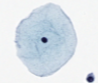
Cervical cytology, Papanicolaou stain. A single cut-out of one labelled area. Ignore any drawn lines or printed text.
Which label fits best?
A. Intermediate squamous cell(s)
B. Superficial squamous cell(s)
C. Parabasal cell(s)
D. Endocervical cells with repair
B. Superficial squamous cell(s)